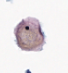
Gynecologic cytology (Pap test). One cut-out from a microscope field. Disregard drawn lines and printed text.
{"finding": "superficial squamous cell(s)", "category": "normal cellular component"}